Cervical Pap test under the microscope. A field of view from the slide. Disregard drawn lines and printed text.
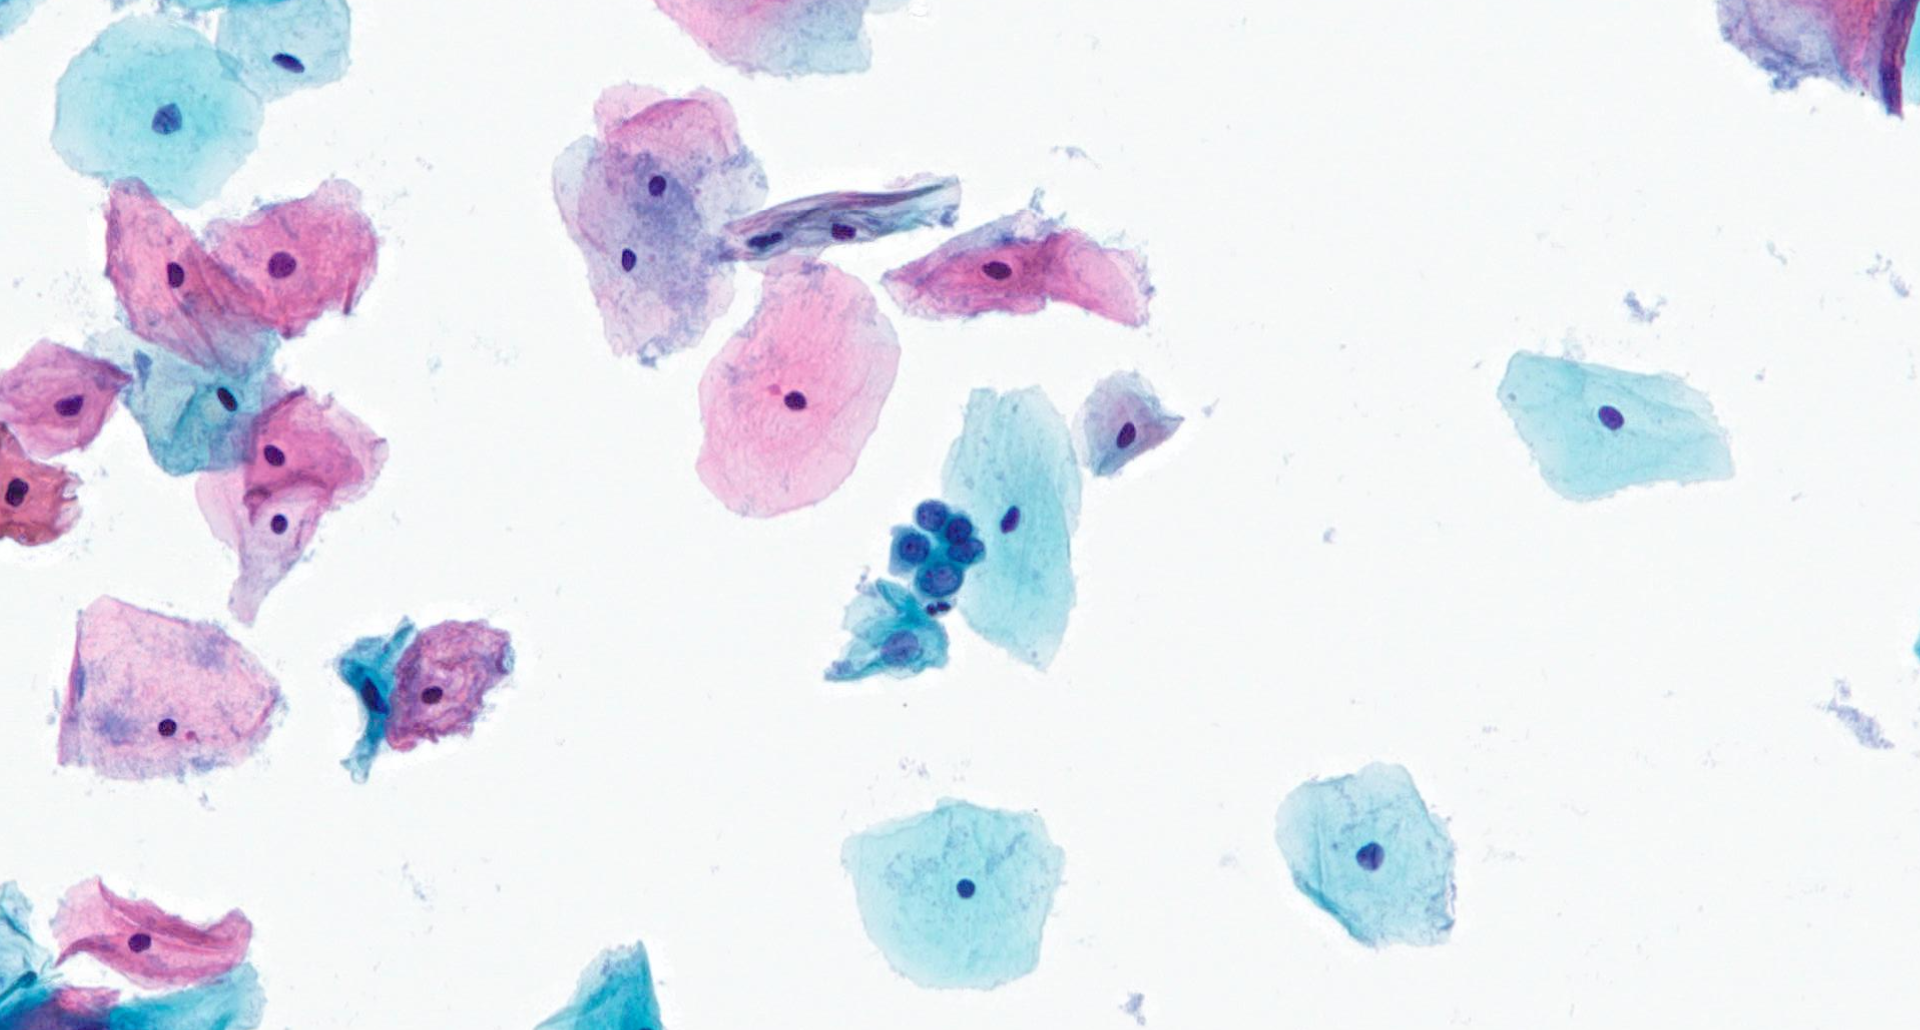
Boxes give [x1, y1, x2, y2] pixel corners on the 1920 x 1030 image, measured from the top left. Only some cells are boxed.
Superficial squamous cell(s) at [27, 586, 295, 789]
Superficial squamous cell(s) at [302, 606, 537, 798]
Superficial squamous cell(s) at [810, 794, 1108, 1010]
Squamous metaplasia at [857, 482, 1006, 631]
Intermediate squamous cell(s) at [1254, 755, 1498, 963]
Intermediate squamous cell(s) at [1473, 311, 1769, 514]